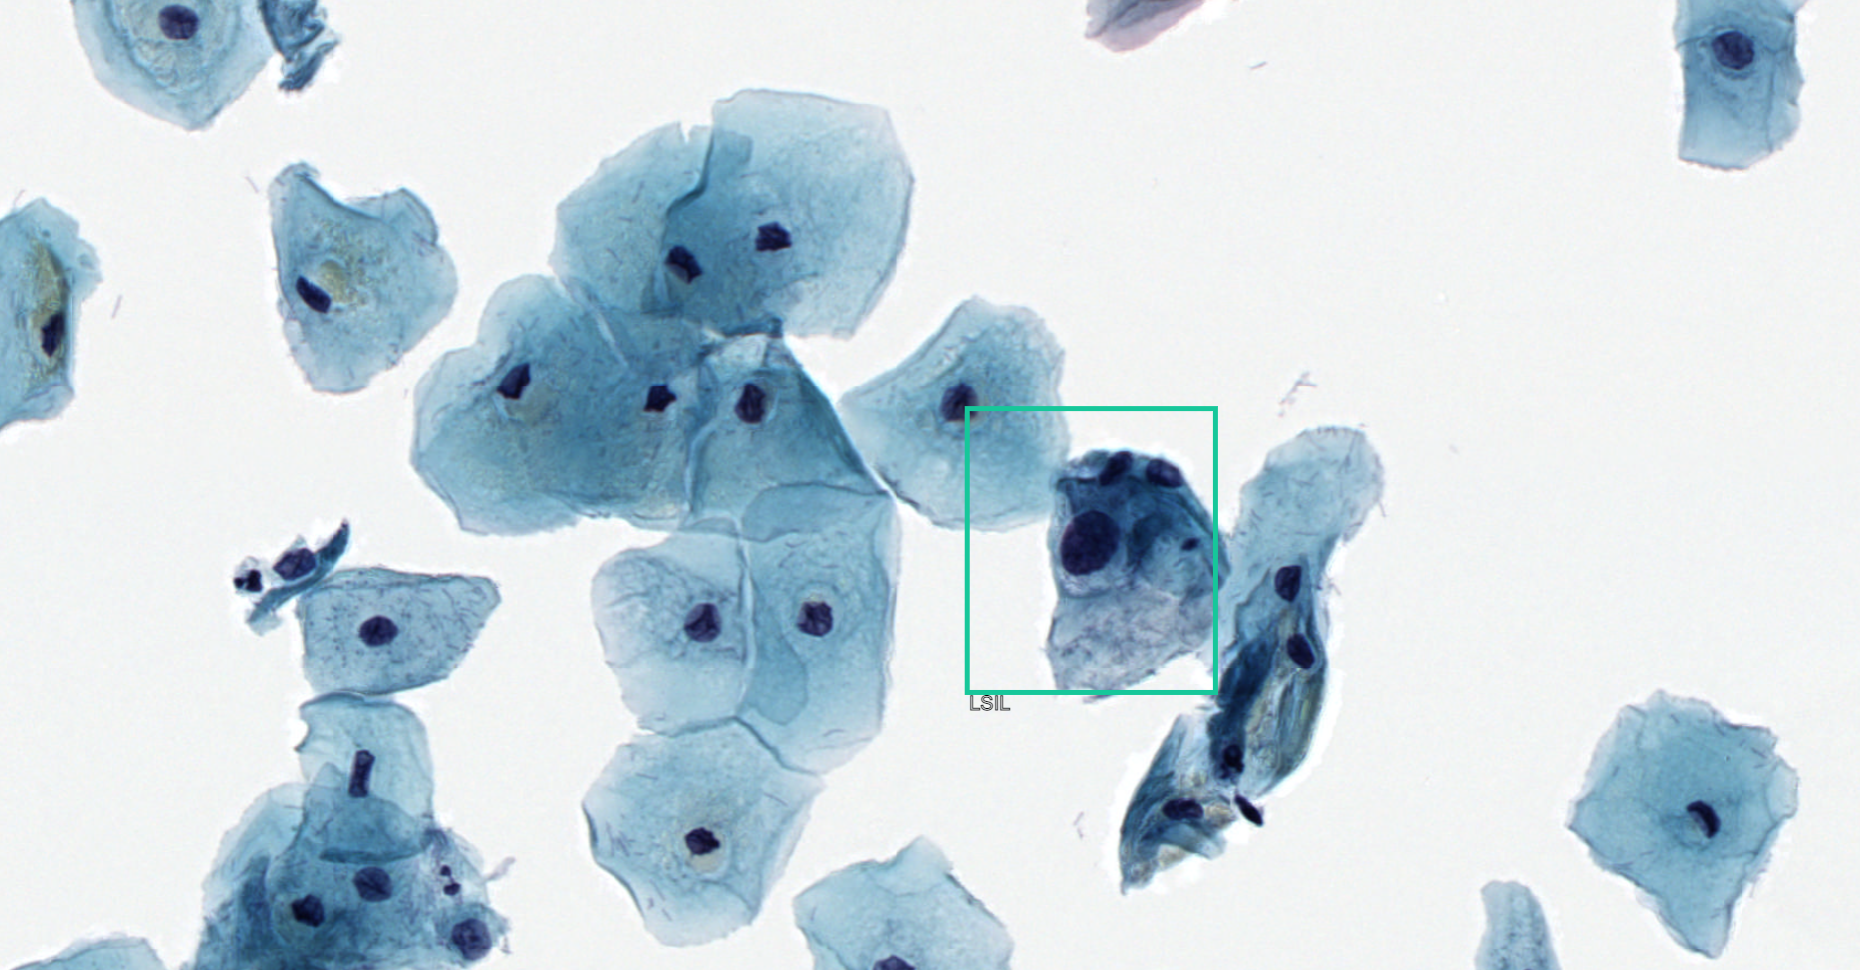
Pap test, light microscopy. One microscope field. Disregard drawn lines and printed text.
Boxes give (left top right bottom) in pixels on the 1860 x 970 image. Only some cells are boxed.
- (997 417 1265 724): LSIL